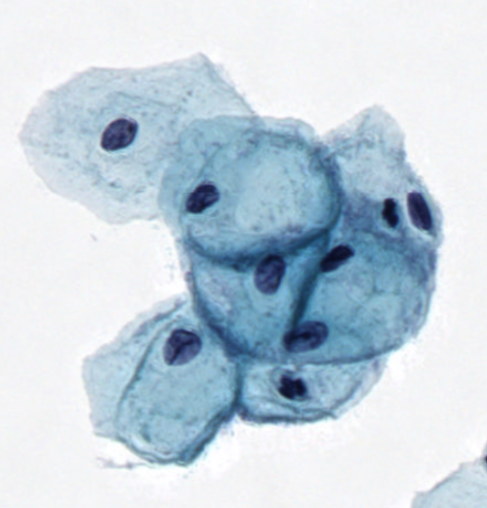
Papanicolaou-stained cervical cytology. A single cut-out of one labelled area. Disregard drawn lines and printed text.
{"finding": "intermediate squamous cell(s)", "category": "normal cellular component"}